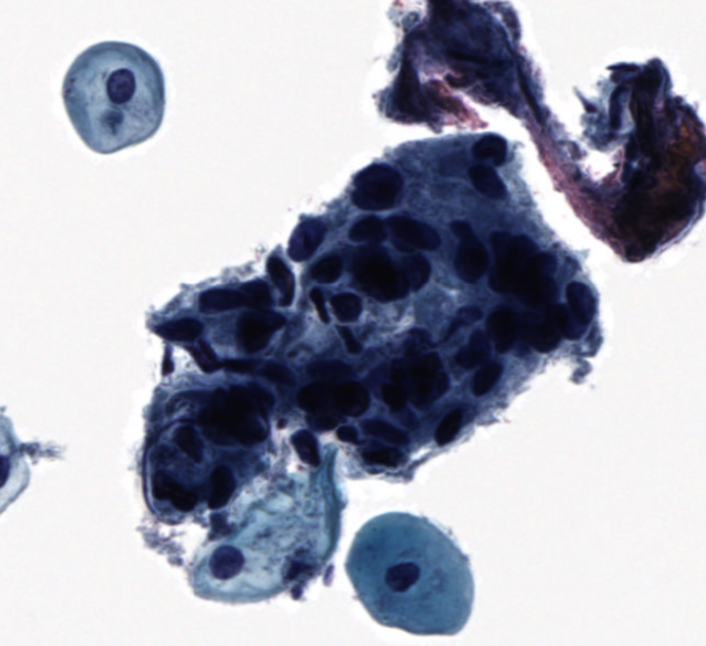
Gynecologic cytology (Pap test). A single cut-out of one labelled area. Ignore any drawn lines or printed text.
Finding: atypical endocervical cells, not otherwise specified
Category: epithelial cell abnormality, glandular